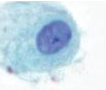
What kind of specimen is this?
Cervical cytology, Papanicolaou stain.
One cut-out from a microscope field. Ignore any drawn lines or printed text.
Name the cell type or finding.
Interpretation: squamous metaplasia.